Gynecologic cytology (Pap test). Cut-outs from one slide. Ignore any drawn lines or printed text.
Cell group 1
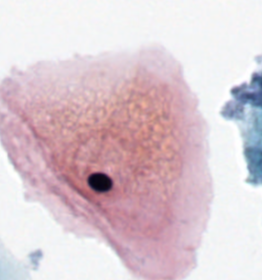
Read as superficial squamous cell(s).
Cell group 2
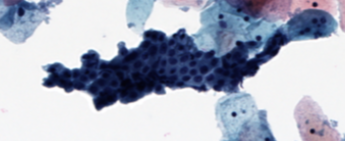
This shows endocervical glandular cell(s).
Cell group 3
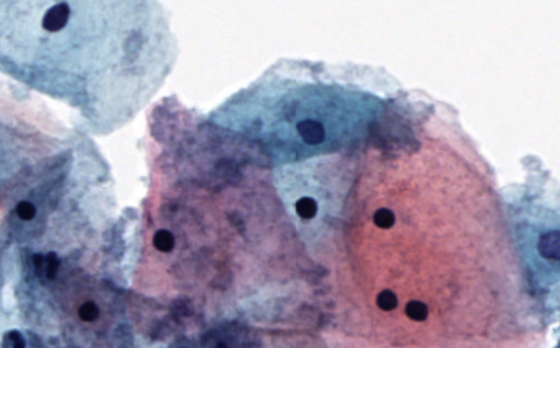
Read as shift in flora suggestive of bacterial vaginosis.
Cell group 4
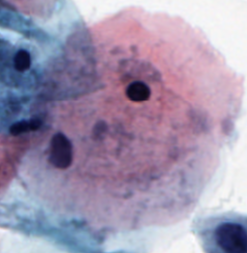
Shift in flora suggestive of bacterial vaginosis.
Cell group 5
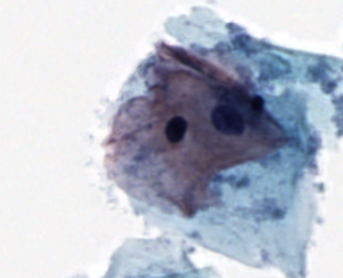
Shift in flora suggestive of bacterial vaginosis. Category: organism.